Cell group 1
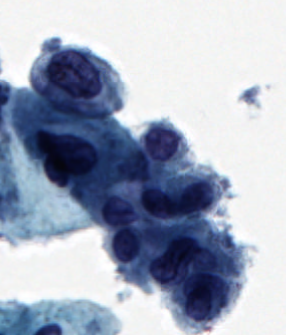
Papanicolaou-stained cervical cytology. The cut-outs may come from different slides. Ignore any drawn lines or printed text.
Finding: high-grade squamous intraepithelial lesion (HSIL)
Category: epithelial cell abnormality, squamous
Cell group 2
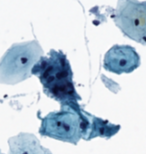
Finding: Candida spp.
Category: organism
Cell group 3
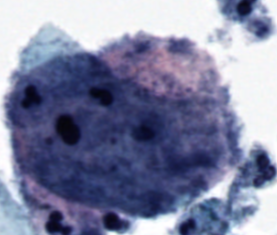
Finding: Gardnerella vaginalis (shift in flora suggestive of bacterial vaginosis)
Category: organism